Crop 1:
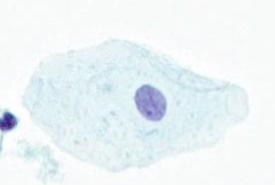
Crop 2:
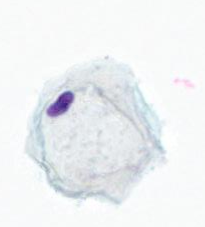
Cervical Pap test under the microscope.
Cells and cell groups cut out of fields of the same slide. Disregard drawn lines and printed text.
Crop 1: intermediate squamous cell(s)
Crop 2: superficial squamous cell(s)